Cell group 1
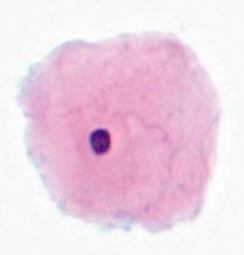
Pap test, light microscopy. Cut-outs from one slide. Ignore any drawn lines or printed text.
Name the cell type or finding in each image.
Superficial squamous cell(s). Category: normal cellular component.
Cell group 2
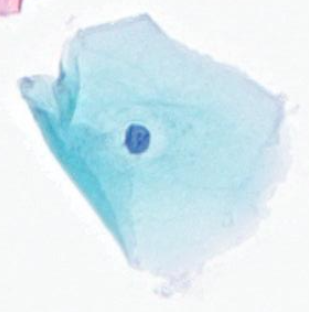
The finding here is superficial squamous cell(s).
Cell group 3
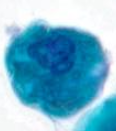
Cellular changes consistent with herpes simplex virus. Category: organism.
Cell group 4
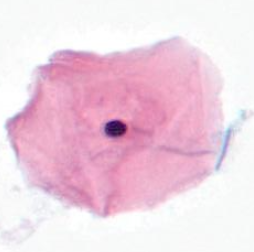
Superficial squamous cell(s). Category: normal cellular component.
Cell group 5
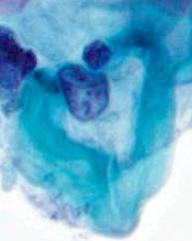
Interpretation: LSIL.